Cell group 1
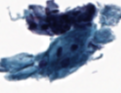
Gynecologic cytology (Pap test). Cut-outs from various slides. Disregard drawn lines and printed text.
The finding here is Gardnerella vaginalis.
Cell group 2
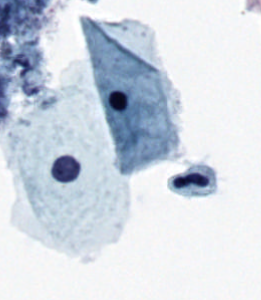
Intermediate squamous cell(s). Category: normal cellular component.